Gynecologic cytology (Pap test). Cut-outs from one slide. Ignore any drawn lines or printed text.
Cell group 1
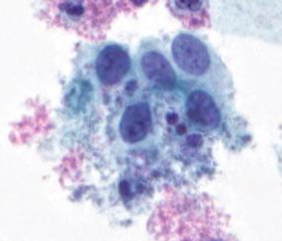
Read as high-grade squamous intraepithelial lesion (HSIL).
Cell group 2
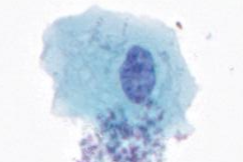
Interpretation: low-grade squamous intraepithelial lesion (LSIL).
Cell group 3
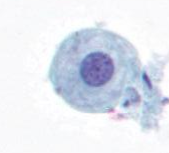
This shows squamous metaplasia.
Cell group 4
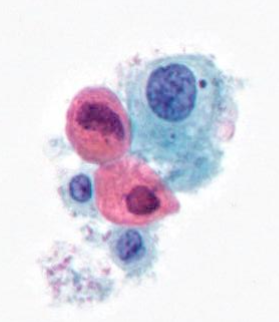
The finding here is atypical squamous cells, cannot exclude HSIL (ASC-H).
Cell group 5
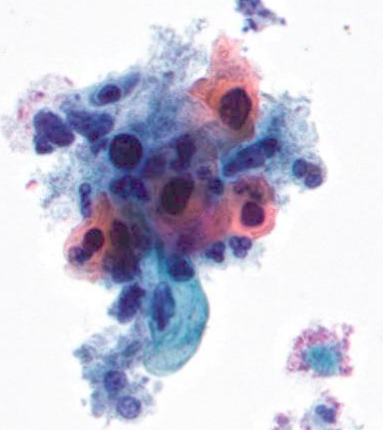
Squamous cell carcinoma. Category: epithelial cell abnormality, squamous.